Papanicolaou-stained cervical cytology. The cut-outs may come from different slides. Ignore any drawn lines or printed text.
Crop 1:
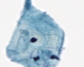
Read as superficial squamous cell(s).
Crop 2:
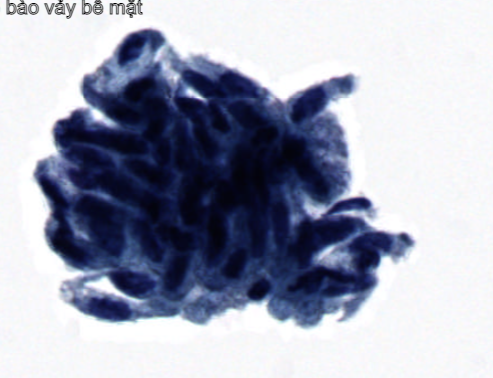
Seen here: endocervical glandular cell(s) (category: normal cellular component).
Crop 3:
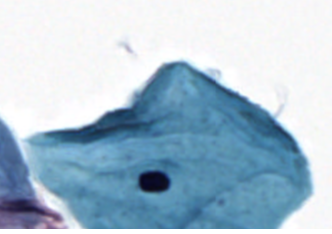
Superficial squamous cell(s). Category: normal cellular component.
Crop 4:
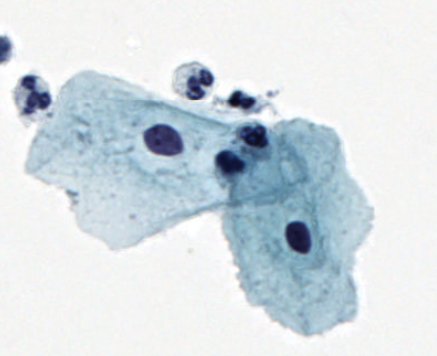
Intermediate squamous cell(s). Category: normal cellular component.